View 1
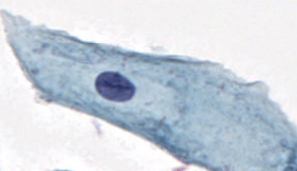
Papanicolaou-stained cervical cytology.
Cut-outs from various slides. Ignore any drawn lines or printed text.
Read as intermediate squamous cell(s).
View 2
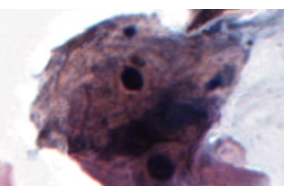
Superficial squamous cell(s).
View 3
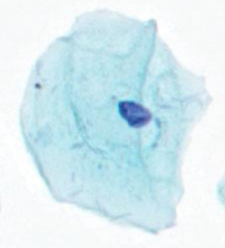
Interpretation: intermediate squamous cell(s).
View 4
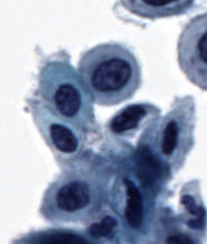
The finding here is high-grade squamous intraepithelial lesion (HSIL).